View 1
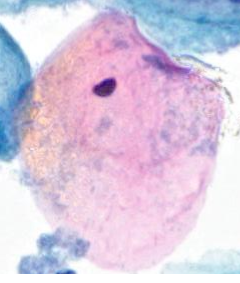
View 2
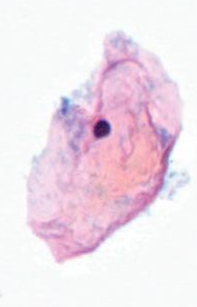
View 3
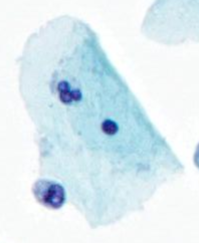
Pap test, light microscopy.
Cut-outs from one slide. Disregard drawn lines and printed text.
View 1: superficial squamous cell(s)
View 2: superficial squamous cell(s)
View 3: intermediate squamous cell(s)